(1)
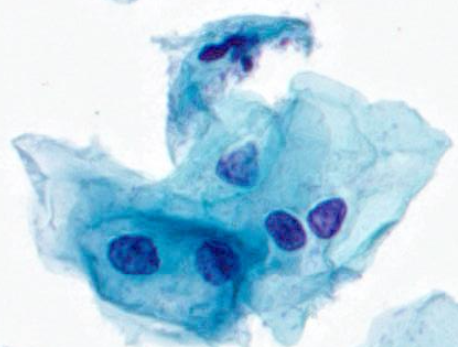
Pap test, light microscopy.
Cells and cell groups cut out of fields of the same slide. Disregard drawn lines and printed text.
Low-grade squamous intraepithelial lesion (LSIL).
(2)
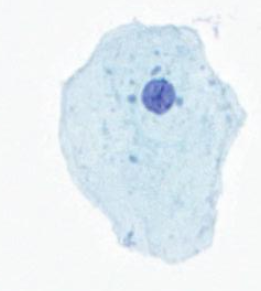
The finding here is intermediate squamous cell(s).
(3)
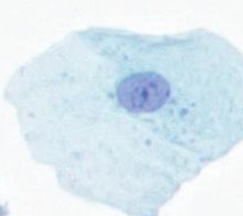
Seen here: intermediate squamous cell(s) (category: normal cellular component).
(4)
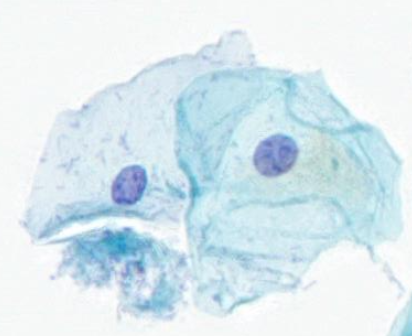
Interpretation: intermediate squamous cell(s).